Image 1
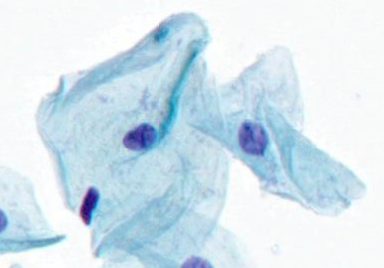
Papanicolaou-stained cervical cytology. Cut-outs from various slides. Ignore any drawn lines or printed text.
Finding: ASC-US
Category: epithelial cell abnormality, squamous
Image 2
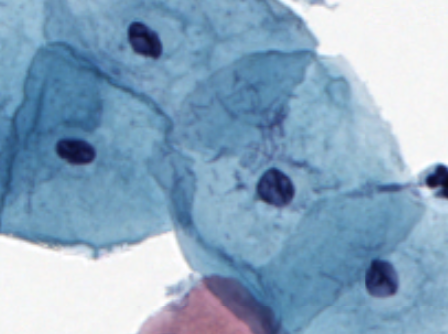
Finding: intermediate squamous cell(s)
Category: normal cellular component
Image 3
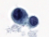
Finding: HSIL
Category: epithelial cell abnormality, squamous
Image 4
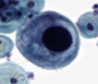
Finding: HSIL
Category: epithelial cell abnormality, squamous
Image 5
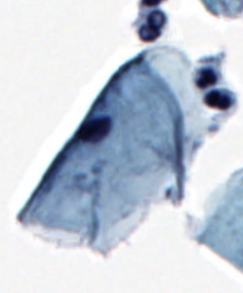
Finding: superficial squamous cell(s)
Category: normal cellular component
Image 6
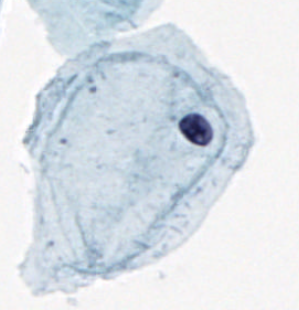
Finding: intermediate squamous cell(s)
Category: normal cellular component